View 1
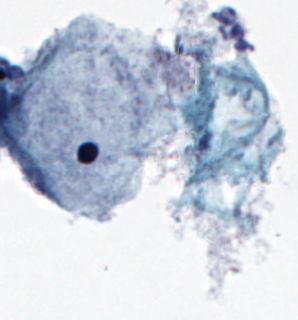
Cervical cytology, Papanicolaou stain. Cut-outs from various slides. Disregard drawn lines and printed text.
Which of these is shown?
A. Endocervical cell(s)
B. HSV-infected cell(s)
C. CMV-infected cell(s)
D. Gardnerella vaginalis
D. Gardnerella vaginalis
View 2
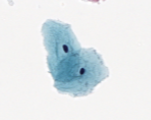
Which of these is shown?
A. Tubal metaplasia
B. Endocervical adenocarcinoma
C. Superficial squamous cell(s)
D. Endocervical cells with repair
C. Superficial squamous cell(s)